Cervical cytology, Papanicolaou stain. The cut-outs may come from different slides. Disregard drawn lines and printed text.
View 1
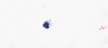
This shows polymorphonuclear neutrophil(s).
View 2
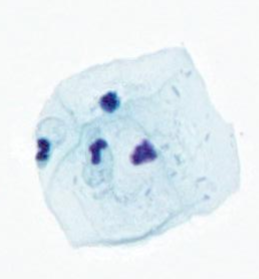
This shows superficial squamous cell(s).
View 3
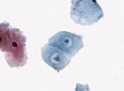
Interpretation: squamous cell(s) with a perinuclear halo.
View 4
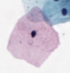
Interpretation: superficial squamous cell(s).